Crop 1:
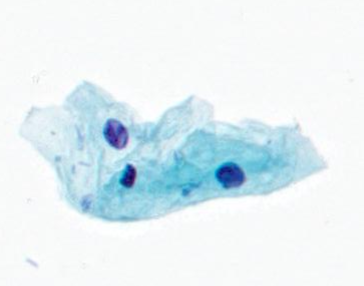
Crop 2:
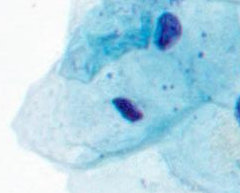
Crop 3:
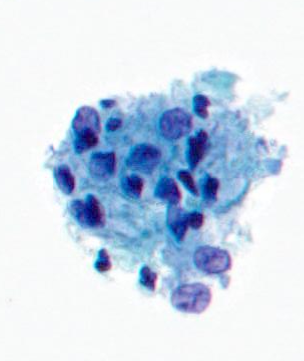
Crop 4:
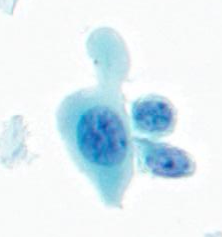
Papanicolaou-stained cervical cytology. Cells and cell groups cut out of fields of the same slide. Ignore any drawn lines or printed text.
Crop 1: atypical squamous cells of undetermined significance (ASC-US)
Crop 2: atypical squamous cells of undetermined significance (ASC-US)
Crop 3: LSIL
Crop 4: ASC-H